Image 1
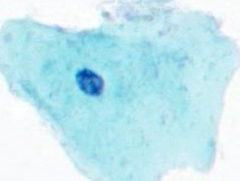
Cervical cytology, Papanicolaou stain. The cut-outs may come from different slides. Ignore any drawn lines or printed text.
Intermediate squamous cell(s). Category: normal cellular component.
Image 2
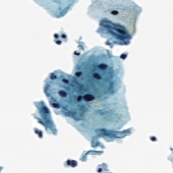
Intermediate squamous cell(s). Category: normal cellular component.
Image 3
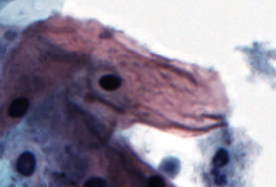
Read as superficial squamous cell(s).